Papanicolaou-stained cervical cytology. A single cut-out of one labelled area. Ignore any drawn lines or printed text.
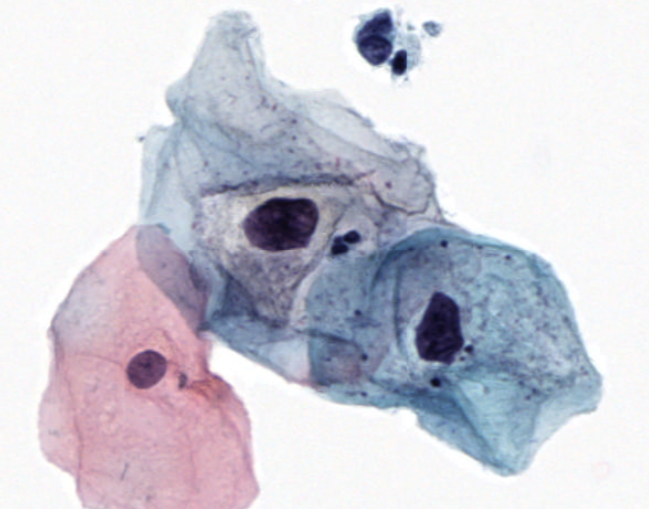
{"finding": "LSIL", "category": "epithelial cell abnormality, squamous"}